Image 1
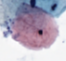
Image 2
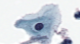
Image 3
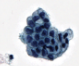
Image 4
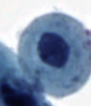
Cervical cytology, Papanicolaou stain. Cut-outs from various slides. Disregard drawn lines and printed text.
{"image_1": "superficial squamous cell(s)", "image_2": "intermediate squamous cell(s)", "image_3": "endocervical cell(s)", "image_4": "parabasal cell(s)"}